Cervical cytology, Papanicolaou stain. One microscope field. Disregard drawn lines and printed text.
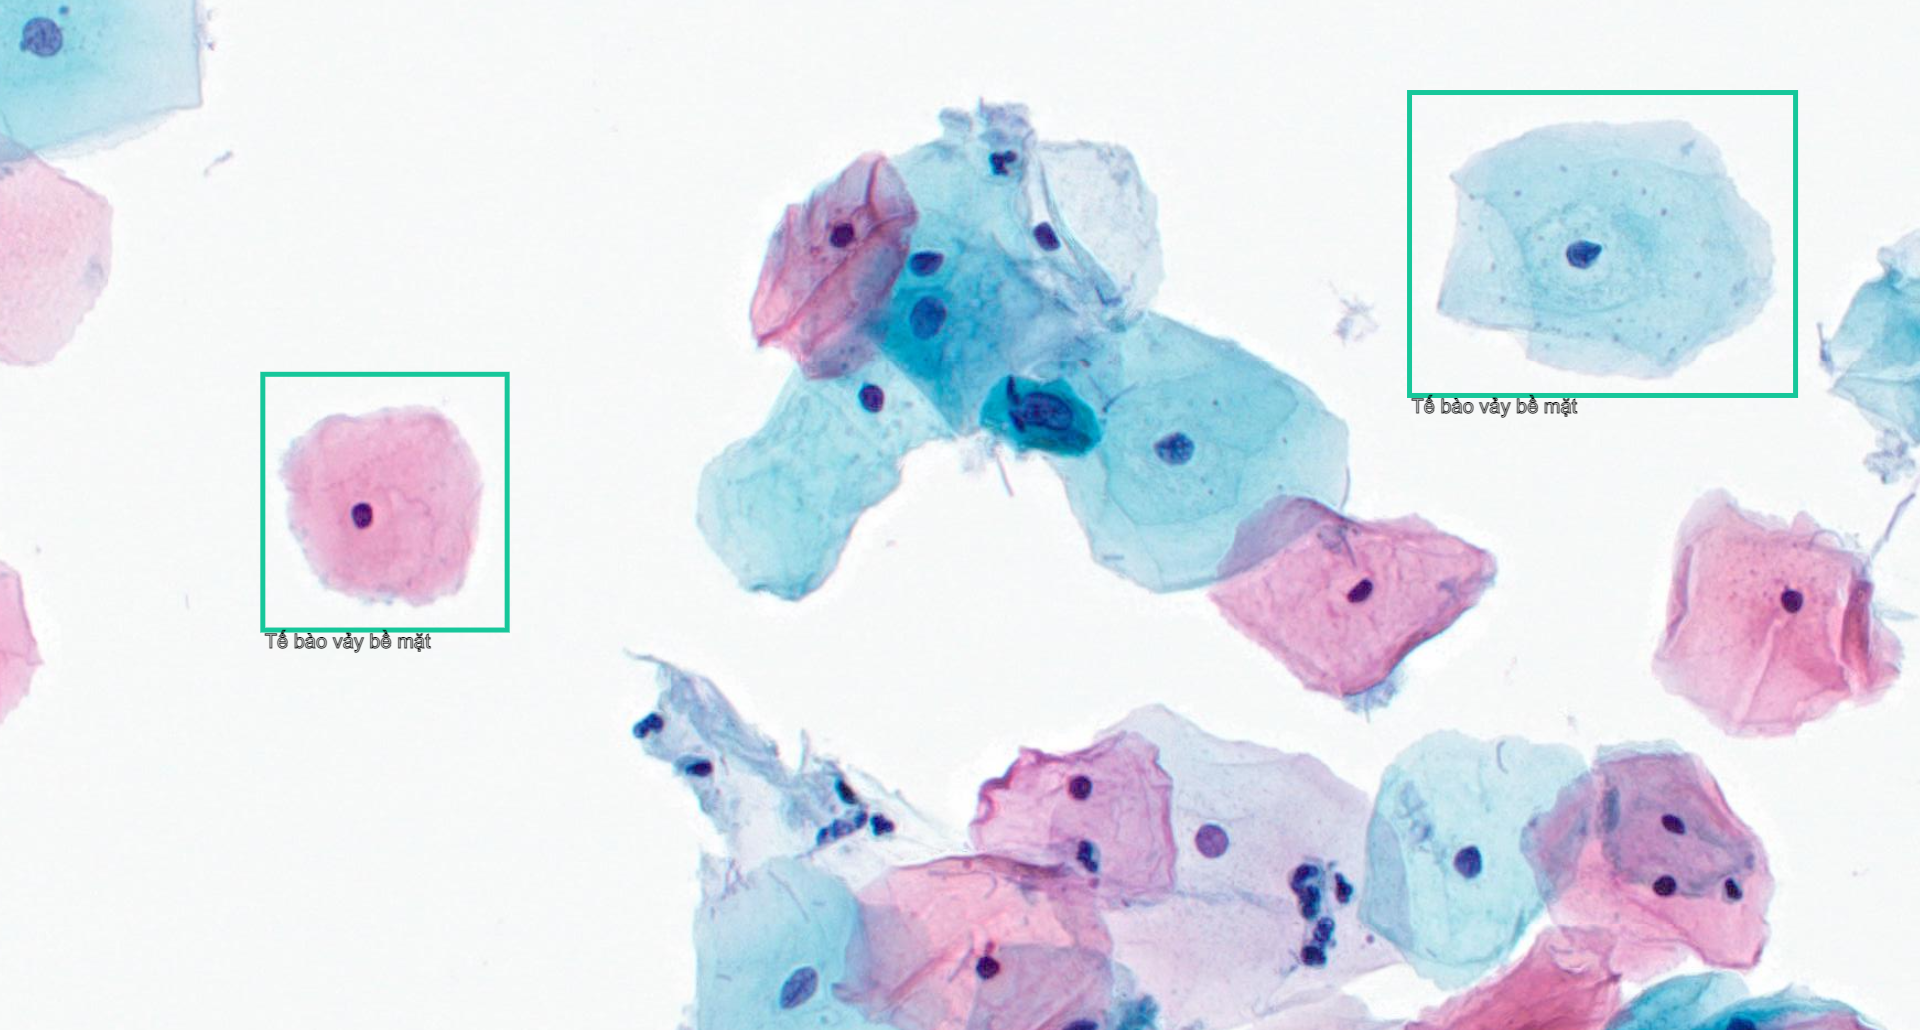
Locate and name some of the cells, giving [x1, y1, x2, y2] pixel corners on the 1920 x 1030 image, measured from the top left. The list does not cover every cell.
1. Superficial squamous cell(s): [263, 374, 507, 630]
2. Atypical squamous cells of undetermined significance (ASC-US): [953, 347, 1110, 496]
3. Superficial squamous cell(s): [1410, 93, 1796, 395]
4. Superficial squamous cell(s): [1647, 474, 1906, 757]